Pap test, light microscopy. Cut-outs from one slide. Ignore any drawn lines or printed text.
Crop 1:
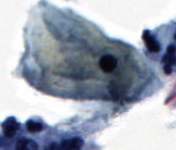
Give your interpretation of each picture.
The finding here is superficial squamous cell(s).
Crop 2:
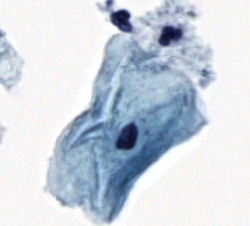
Superficial squamous cell(s).
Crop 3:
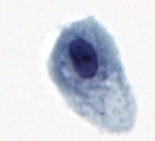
Intermediate squamous cell(s).
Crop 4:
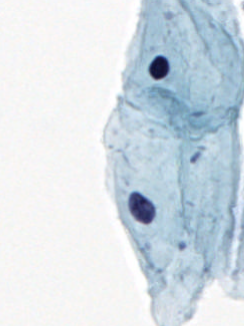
Seen here: superficial squamous cell(s) (category: normal cellular component).
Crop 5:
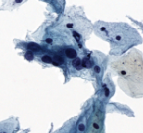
LSIL. Category: epithelial cell abnormality, squamous.